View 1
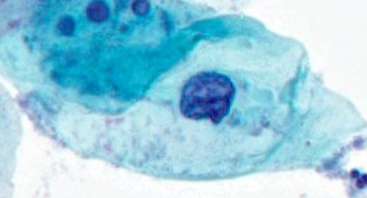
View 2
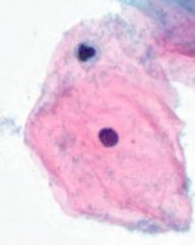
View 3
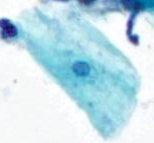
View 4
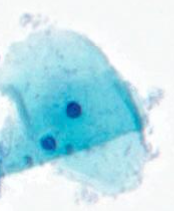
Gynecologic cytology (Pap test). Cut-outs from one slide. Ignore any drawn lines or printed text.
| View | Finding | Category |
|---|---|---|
| 1 | low-grade squamous intraepithelial lesion (LSIL) | epithelial cell abnormality, squamous |
| 2 | superficial squamous cell(s) | normal cellular component |
| 3 | superficial squamous cell(s) | normal cellular component |
| 4 | superficial squamous cell(s) | normal cellular component |